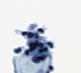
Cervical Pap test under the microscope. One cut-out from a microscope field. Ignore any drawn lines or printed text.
The finding here is neutrophil(s).